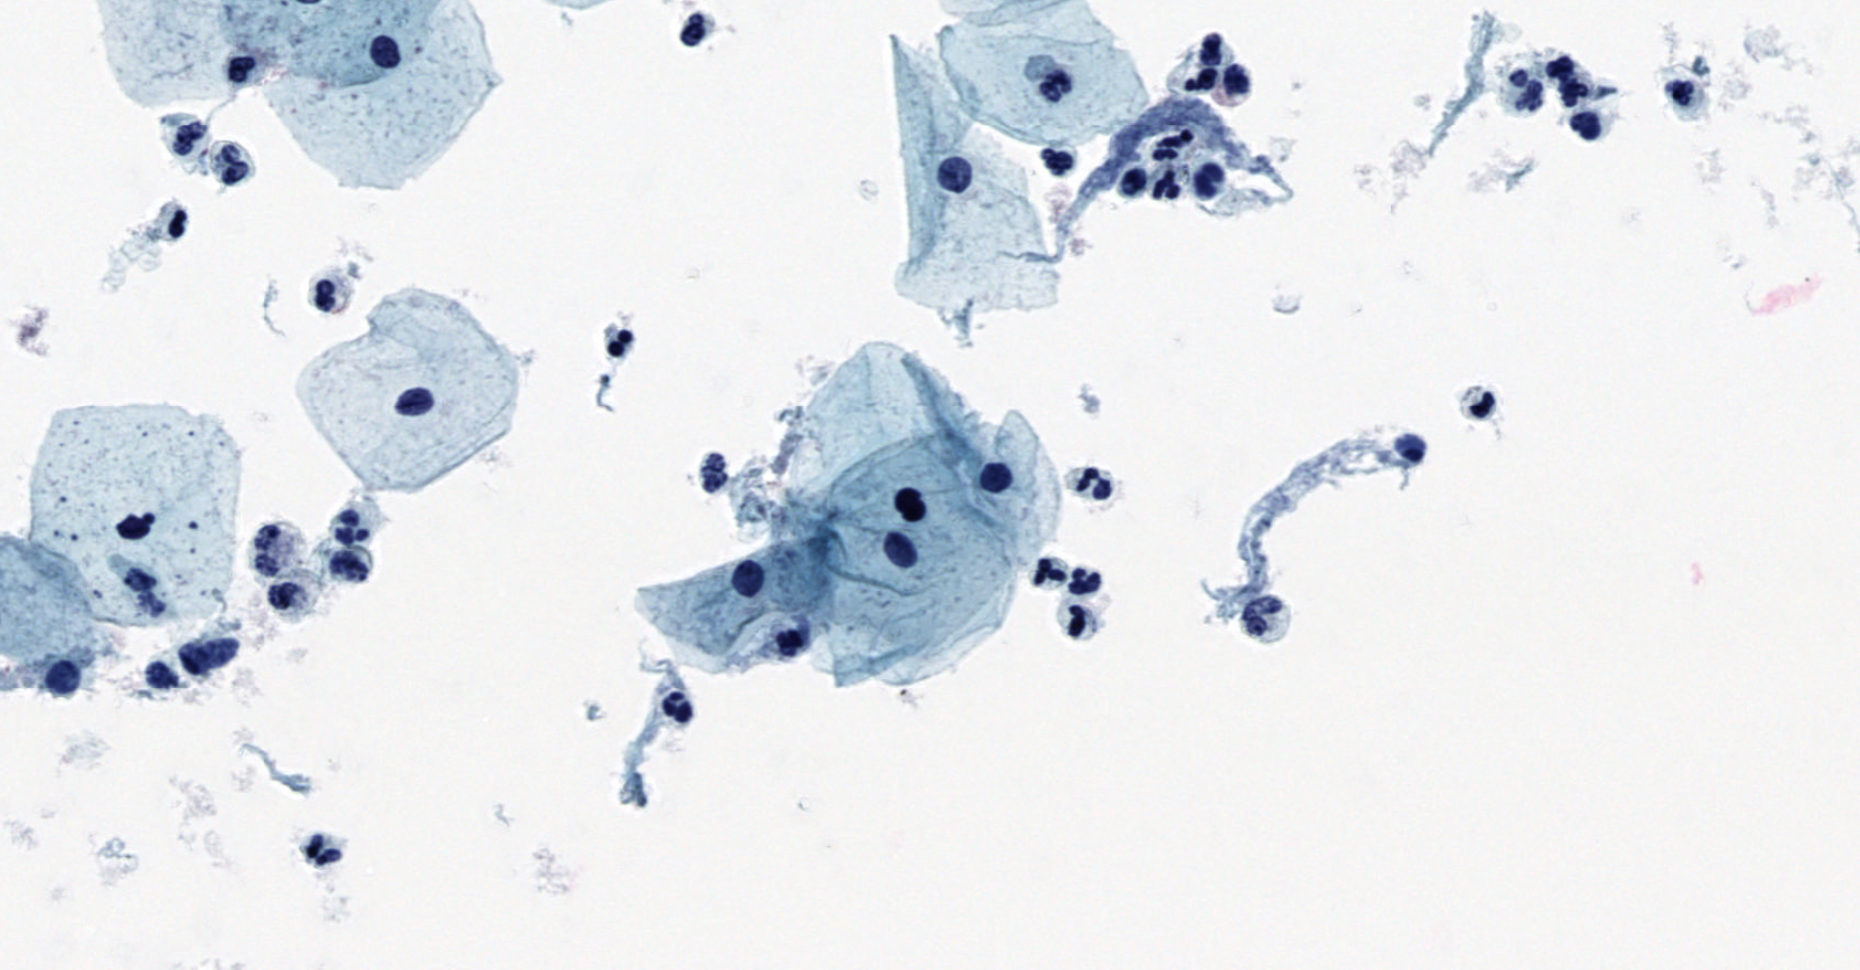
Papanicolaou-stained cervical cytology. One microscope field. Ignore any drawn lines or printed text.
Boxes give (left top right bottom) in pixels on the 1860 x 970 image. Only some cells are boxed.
1. Superficial squamous cell(s): (98 0 564 224)
2. Neutrophil(s): (286 805 426 936)
3. Intermediate squamous cell(s): (288 300 566 545)
4. Intermediate squamous cell(s): (597 377 1117 759)
5. Neutrophil(s): (664 10 763 71)
6. Intermediate squamous cell(s): (841 5 1298 342)
7. Neutrophil(s): (1434 357 1584 471)
8. Neutrophil(s): (1458 0 1761 193)